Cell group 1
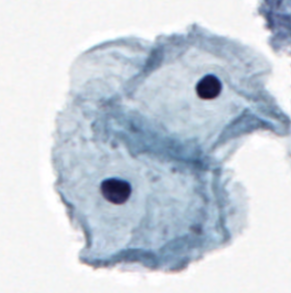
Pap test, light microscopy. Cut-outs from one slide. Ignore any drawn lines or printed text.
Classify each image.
Superficial squamous cell(s). Category: normal cellular component.
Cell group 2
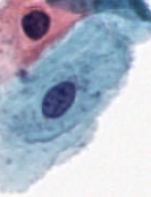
Seen here: intermediate squamous cell(s) (category: normal cellular component).
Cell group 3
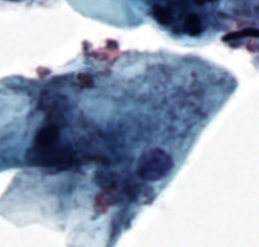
Interpretation: intermediate squamous cell(s).
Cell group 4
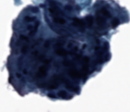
Endocervical glandular cell(s).
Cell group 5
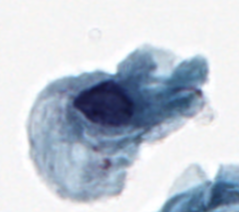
Atypical squamous cells of undetermined significance (ASC-US).